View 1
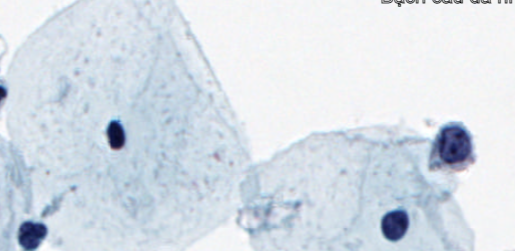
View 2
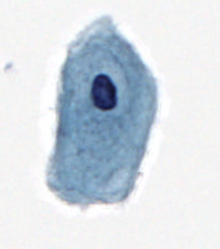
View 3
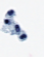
Gynecologic cytology (Pap test).
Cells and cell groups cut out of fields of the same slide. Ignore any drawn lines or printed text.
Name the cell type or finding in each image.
View 1: superficial squamous cell(s)
View 2: intermediate squamous cell(s)
View 3: polymorphonuclear neutrophil(s)